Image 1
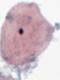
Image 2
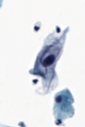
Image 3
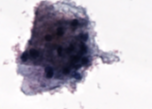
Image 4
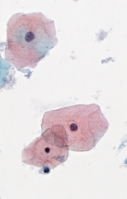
Pap test, light microscopy.
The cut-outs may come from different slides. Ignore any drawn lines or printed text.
Image 1: superficial squamous cell(s)
Image 2: LSIL
Image 3: Gardnerella vaginalis
Image 4: superficial squamous cell(s)